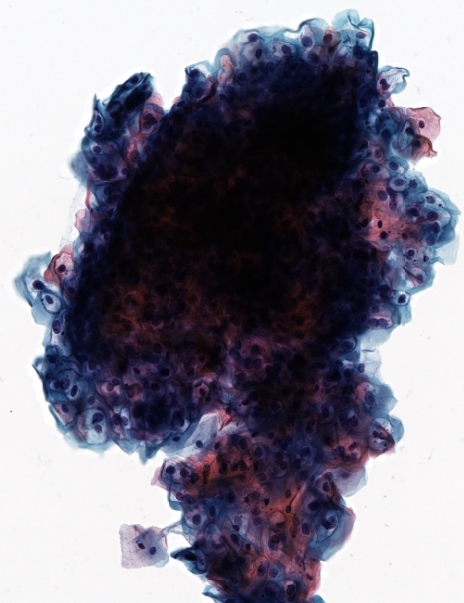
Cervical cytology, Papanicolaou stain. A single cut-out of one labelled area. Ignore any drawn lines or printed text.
Finding: low-grade squamous intraepithelial lesion (LSIL)
Category: epithelial cell abnormality, squamous